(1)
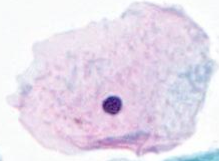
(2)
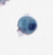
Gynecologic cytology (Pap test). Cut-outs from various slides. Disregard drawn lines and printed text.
Image 1: superficial squamous cell(s)
Image 2: parabasal cell(s)